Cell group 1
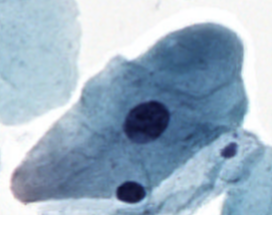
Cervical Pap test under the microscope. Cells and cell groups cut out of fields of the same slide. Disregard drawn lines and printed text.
ASC-US.
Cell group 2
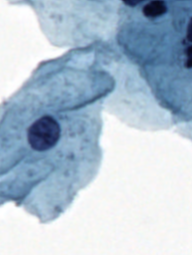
Seen here: intermediate squamous cell(s) (category: normal cellular component).
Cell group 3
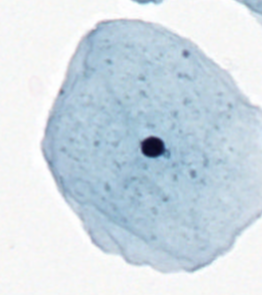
Superficial squamous cell(s). Category: normal cellular component.
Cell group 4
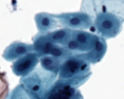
Interpretation: squamous metaplasia.
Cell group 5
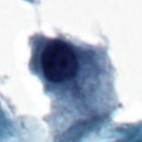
Interpretation: ASC-US.
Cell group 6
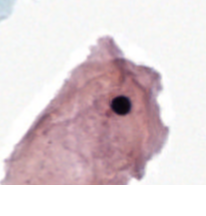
Read as superficial squamous cell(s).